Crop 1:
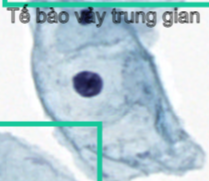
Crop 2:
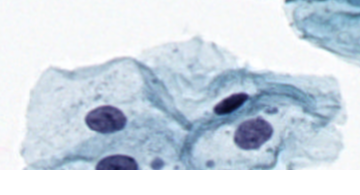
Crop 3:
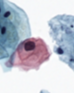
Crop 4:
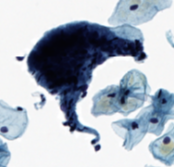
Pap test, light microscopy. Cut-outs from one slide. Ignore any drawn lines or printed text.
Crop 1: intermediate squamous cell(s)
Crop 2: intermediate squamous cell(s)
Crop 3: atypical squamous cells of undetermined significance (ASC-US)
Crop 4: endocervical cell(s)